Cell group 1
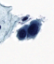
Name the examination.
Papanicolaou-stained cervical cytology.
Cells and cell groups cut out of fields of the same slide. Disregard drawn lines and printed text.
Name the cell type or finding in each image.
Read as HSIL.
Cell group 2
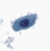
The finding here is squamous metaplasia.
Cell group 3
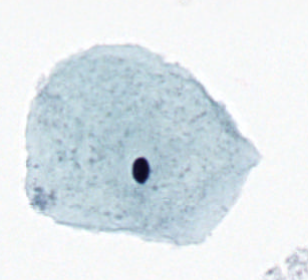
This shows superficial squamous cell(s).
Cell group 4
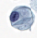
Read as intermediate squamous cell(s).
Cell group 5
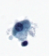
Read as squamous metaplasia.
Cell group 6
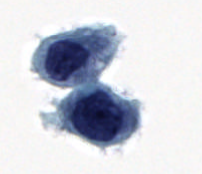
This shows HSIL.
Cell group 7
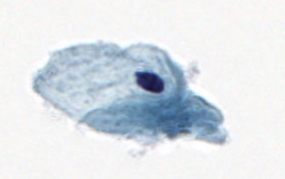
This shows superficial squamous cell(s).
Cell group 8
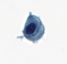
Interpretation: HSIL.